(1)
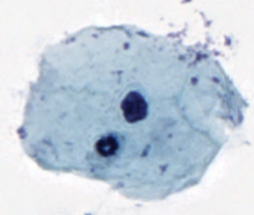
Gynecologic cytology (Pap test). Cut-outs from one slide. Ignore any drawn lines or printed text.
This shows intermediate squamous cell(s).
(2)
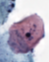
Interpretation: superficial squamous cell(s).
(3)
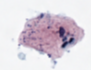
Interpretation: superficial squamous cell(s).
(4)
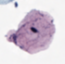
Seen here: superficial squamous cell(s) (category: normal cellular component).
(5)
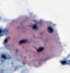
Superficial squamous cell(s).
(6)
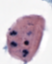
Read as superficial squamous cell(s).
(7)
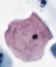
Interpretation: superficial squamous cell(s).
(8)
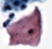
Read as superficial squamous cell(s).